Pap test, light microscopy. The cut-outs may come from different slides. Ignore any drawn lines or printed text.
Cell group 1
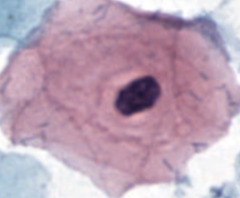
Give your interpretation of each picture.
Seen here: superficial squamous cell(s) (category: normal cellular component).
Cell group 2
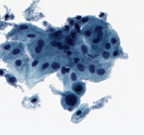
The finding here is HSIL.
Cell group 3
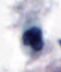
Neutrophil(s).
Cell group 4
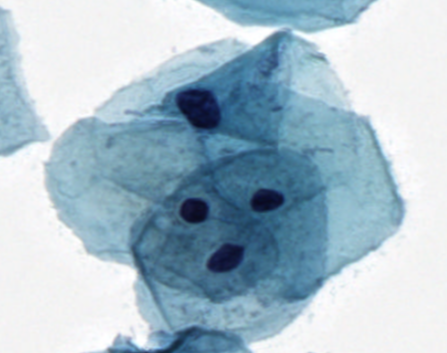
Read as intermediate squamous cell(s).
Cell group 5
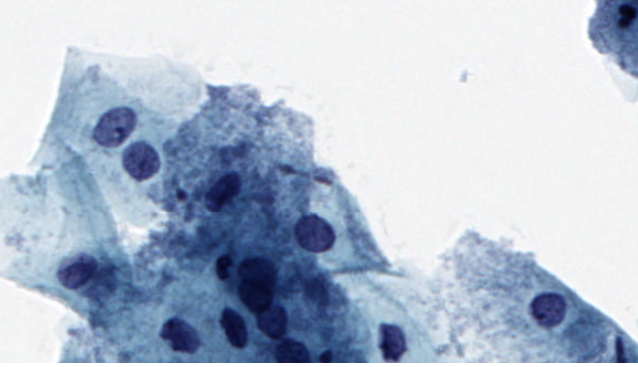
The finding here is fungal organisms morphologically consistent with Candida spp.
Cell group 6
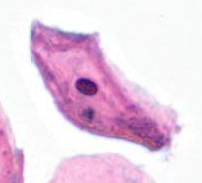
Interpretation: superficial squamous cell(s).
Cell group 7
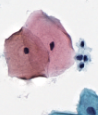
This shows superficial squamous cell(s).
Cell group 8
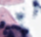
Read as Trichomonas vaginalis.